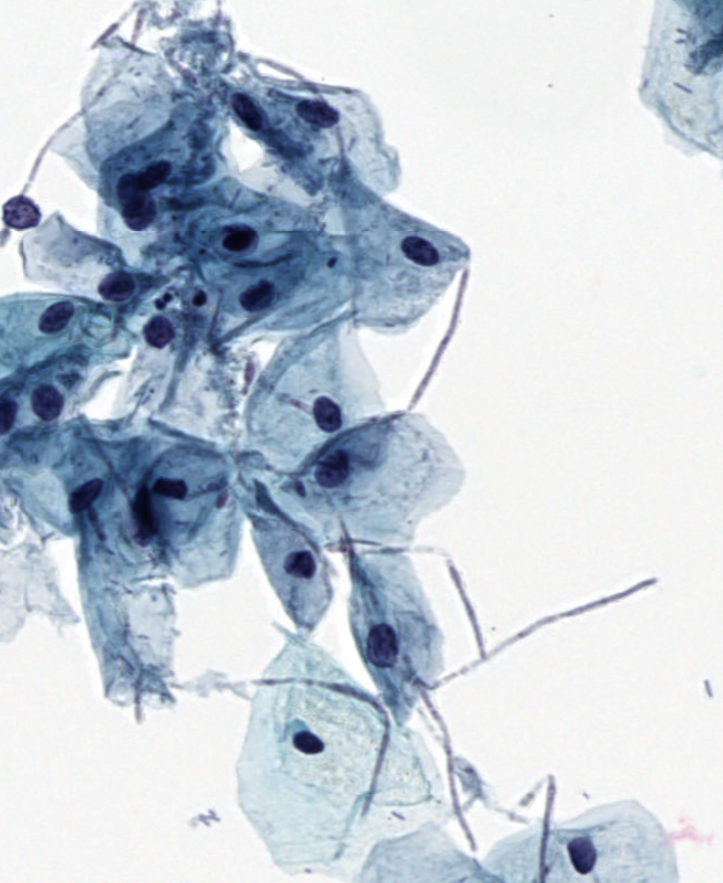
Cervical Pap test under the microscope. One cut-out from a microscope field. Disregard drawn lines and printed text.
Candida spp. Category: organism.